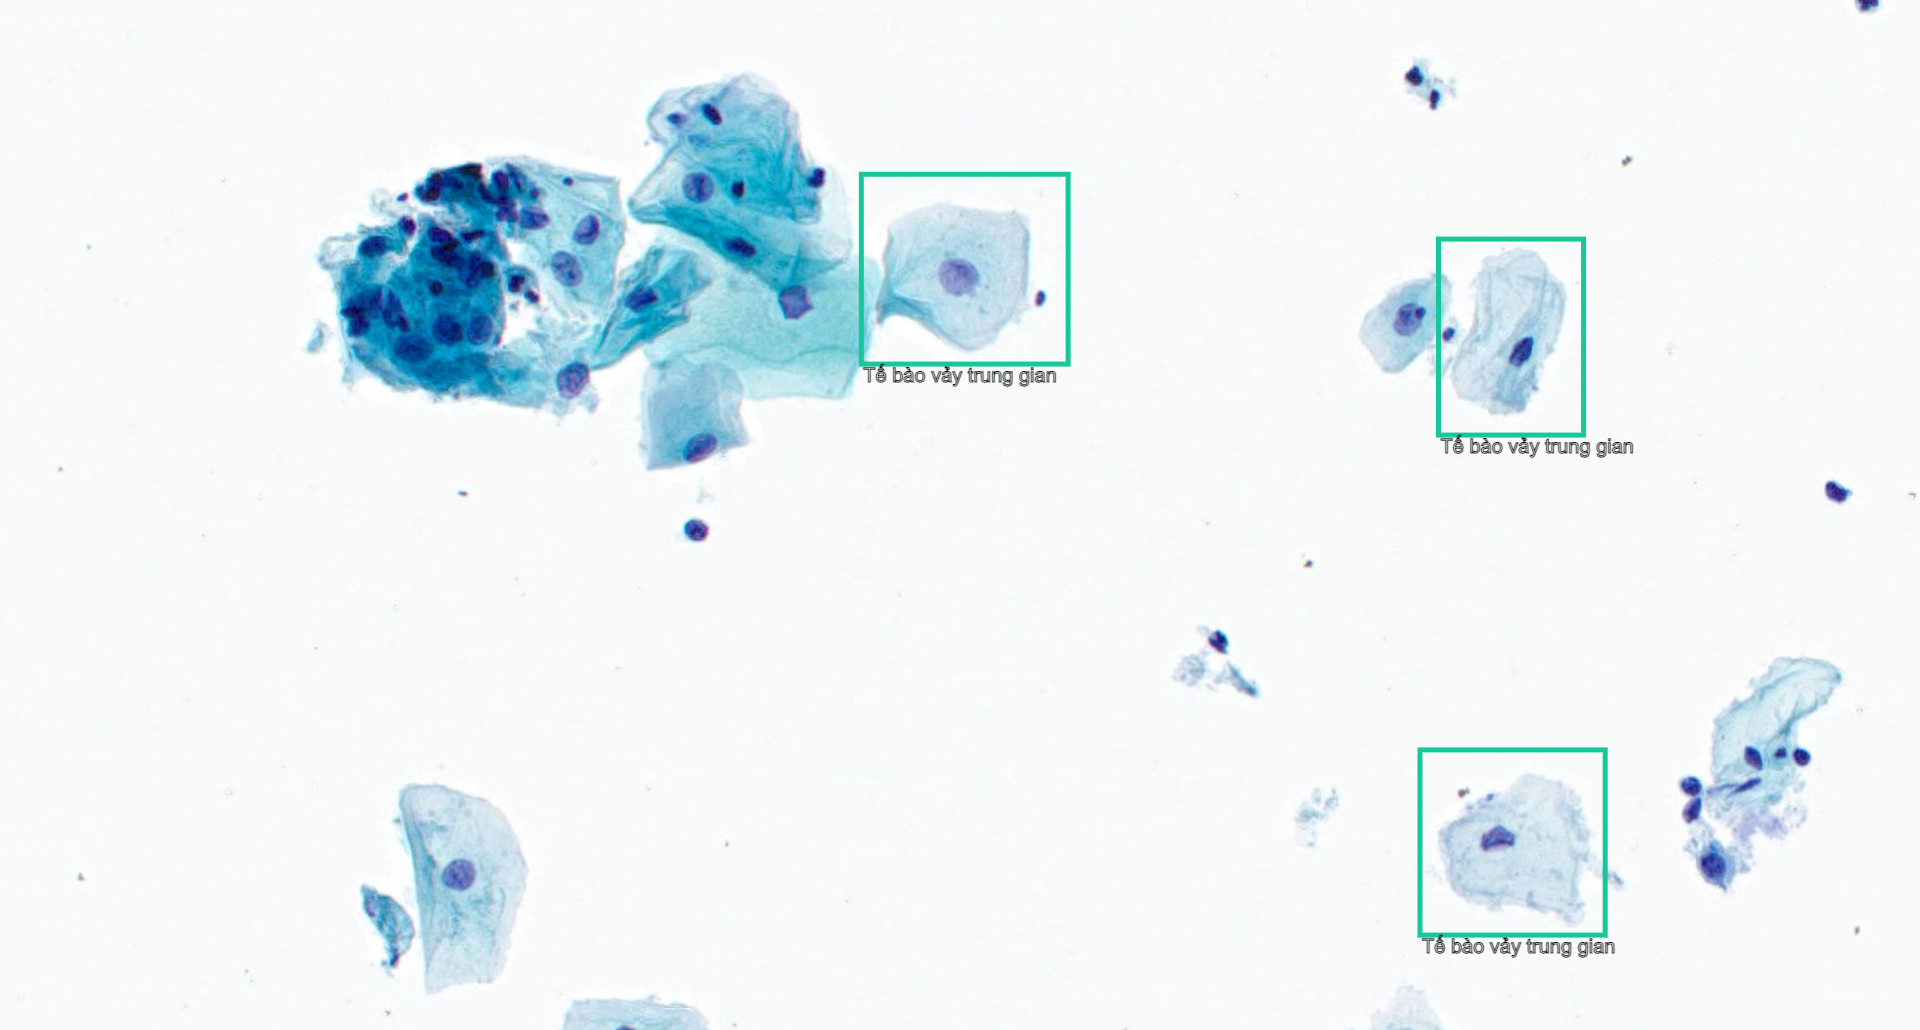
Cervical cytology, Papanicolaou stain.
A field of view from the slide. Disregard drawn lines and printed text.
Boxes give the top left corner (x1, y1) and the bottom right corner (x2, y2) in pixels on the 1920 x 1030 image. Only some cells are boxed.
Intermediate squamous cell(s) at x1=386, y1=762, x2=554, y2=1014
Intermediate squamous cell(s) at x1=861, y1=174, x2=1068, y2=364
ASC-US at x1=1326, y1=253, x2=1469, y2=384
Intermediate squamous cell(s) at x1=1420, y1=750, x2=1605, y2=935
Intermediate squamous cell(s) at x1=1439, y1=239, x2=1584, y2=435